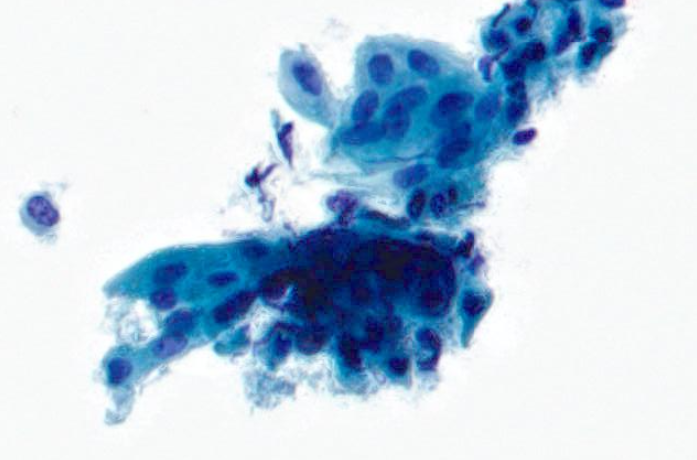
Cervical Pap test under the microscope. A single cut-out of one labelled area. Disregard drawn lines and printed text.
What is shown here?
The finding here is squamous metaplasia.